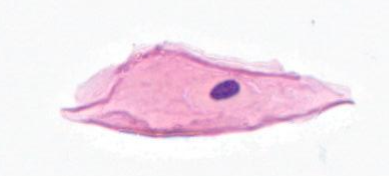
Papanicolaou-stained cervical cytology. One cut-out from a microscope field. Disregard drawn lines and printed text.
The finding here is superficial squamous cell(s).